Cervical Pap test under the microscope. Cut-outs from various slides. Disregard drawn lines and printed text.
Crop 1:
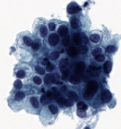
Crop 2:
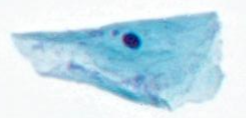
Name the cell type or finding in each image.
Crop 1: LSIL
Crop 2: superficial squamous cell(s)